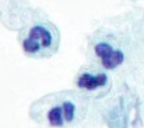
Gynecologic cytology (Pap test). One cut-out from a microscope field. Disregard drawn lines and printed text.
Interpretation: neutrophil(s).